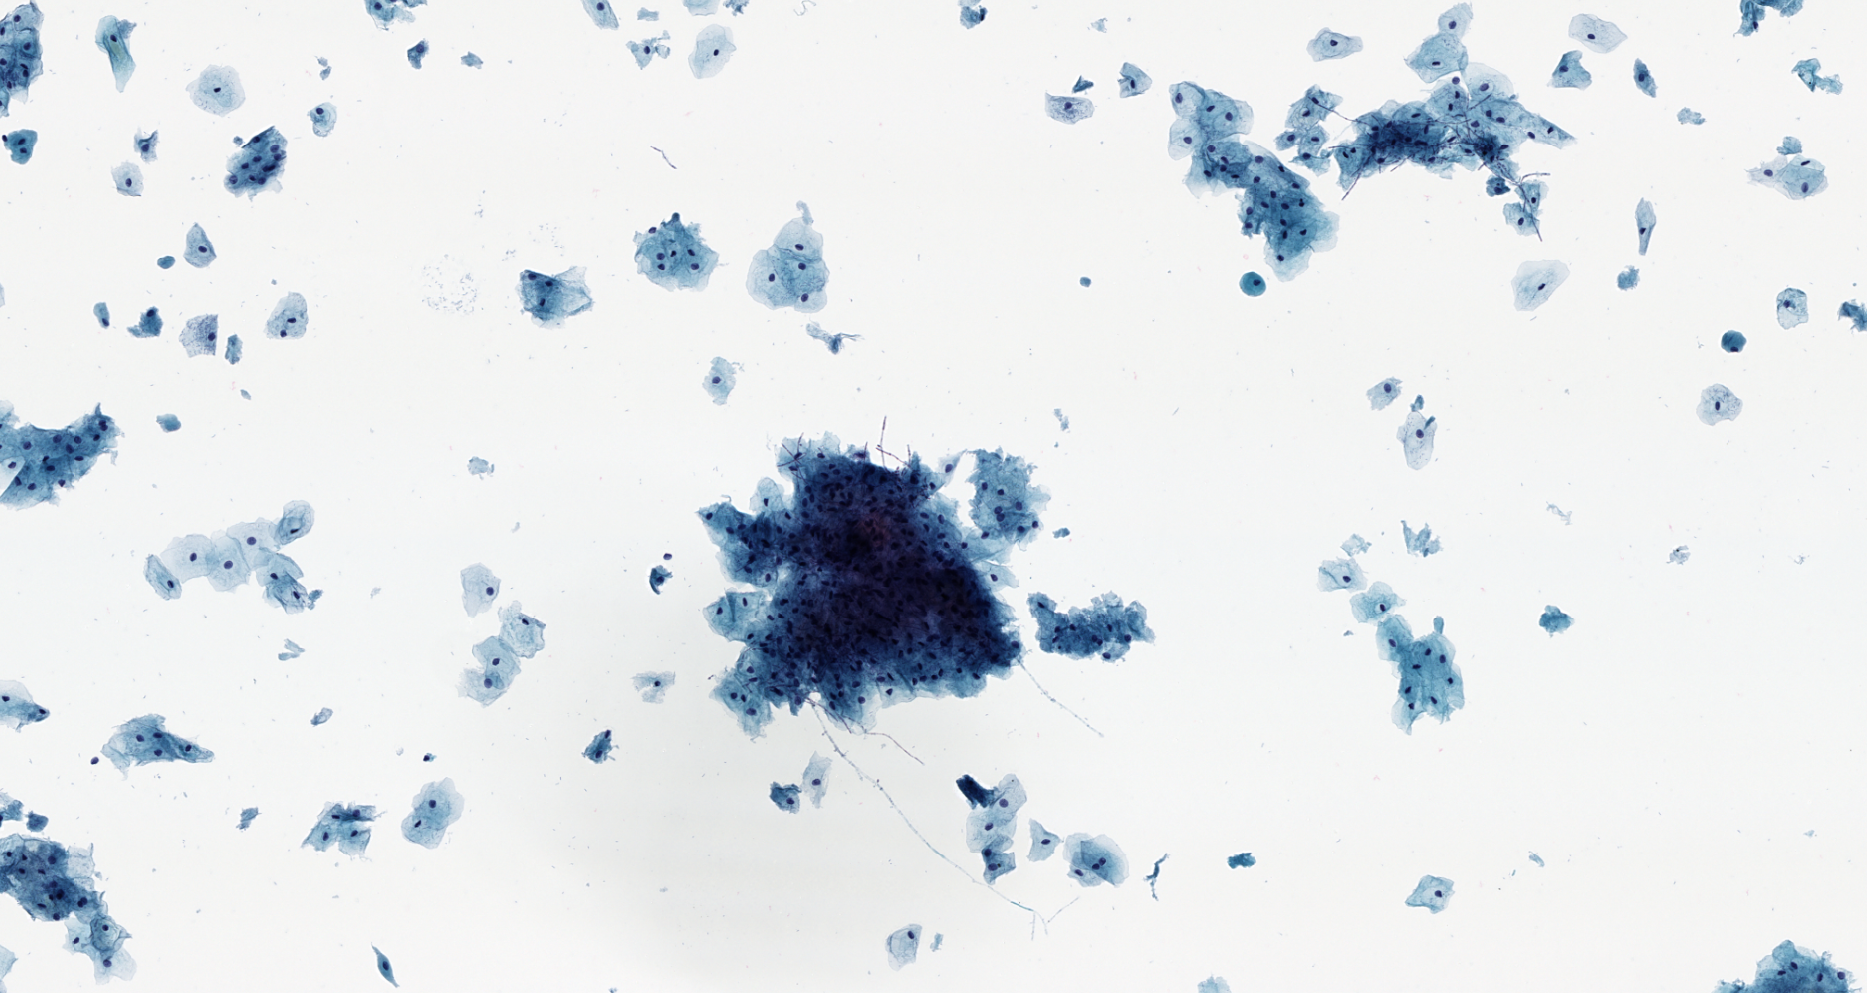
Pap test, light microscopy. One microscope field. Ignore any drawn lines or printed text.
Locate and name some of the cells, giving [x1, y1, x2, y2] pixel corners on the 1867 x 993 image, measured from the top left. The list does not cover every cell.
Superficial squamous cell(s) at [408, 518, 560, 721]
Fungal organisms morphologically consistent with Candida spp. at [637, 118, 690, 176]
Fungal organisms morphologically consistent with Candida spp. at [675, 352, 1127, 946]
Fungal organisms morphologically consistent with Candida spp. at [1275, 9, 1592, 246]